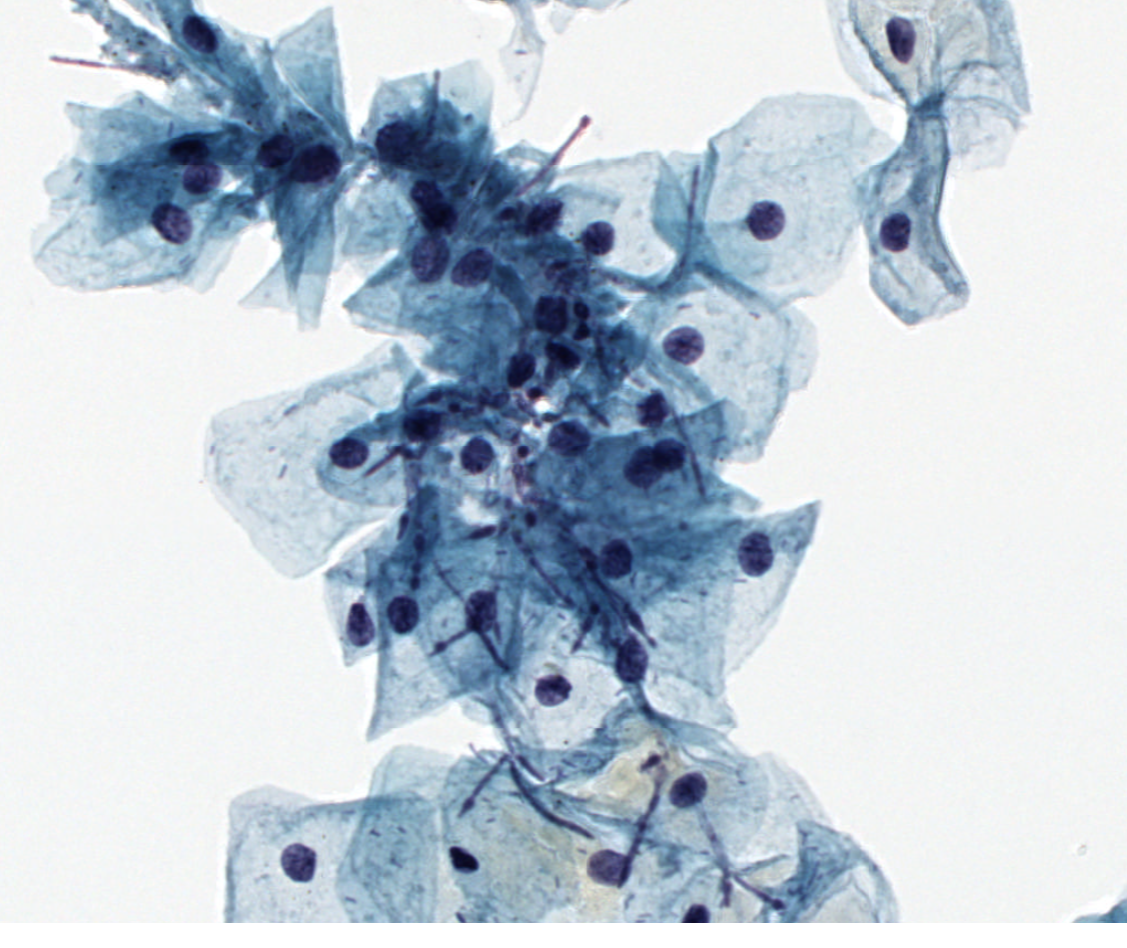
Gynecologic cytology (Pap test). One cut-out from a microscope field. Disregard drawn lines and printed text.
Finding: Candida spp.
Category: organism